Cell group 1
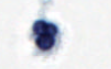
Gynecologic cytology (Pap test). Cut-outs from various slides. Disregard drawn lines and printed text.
{"finding": "neutrophil(s)"}
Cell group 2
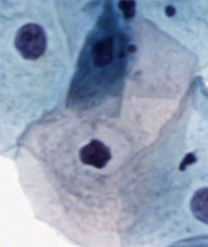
{"finding": "superficial squamous cell(s)", "category": "normal cellular component"}
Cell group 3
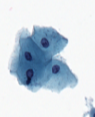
{"finding": "intermediate squamous cell(s)", "category": "normal cellular component"}
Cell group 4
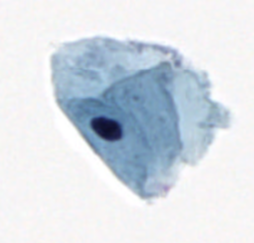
{"finding": "superficial squamous cell(s)", "category": "normal cellular component"}
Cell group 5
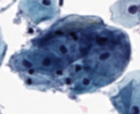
{"finding": "Gardnerella vaginalis", "category": "organism"}